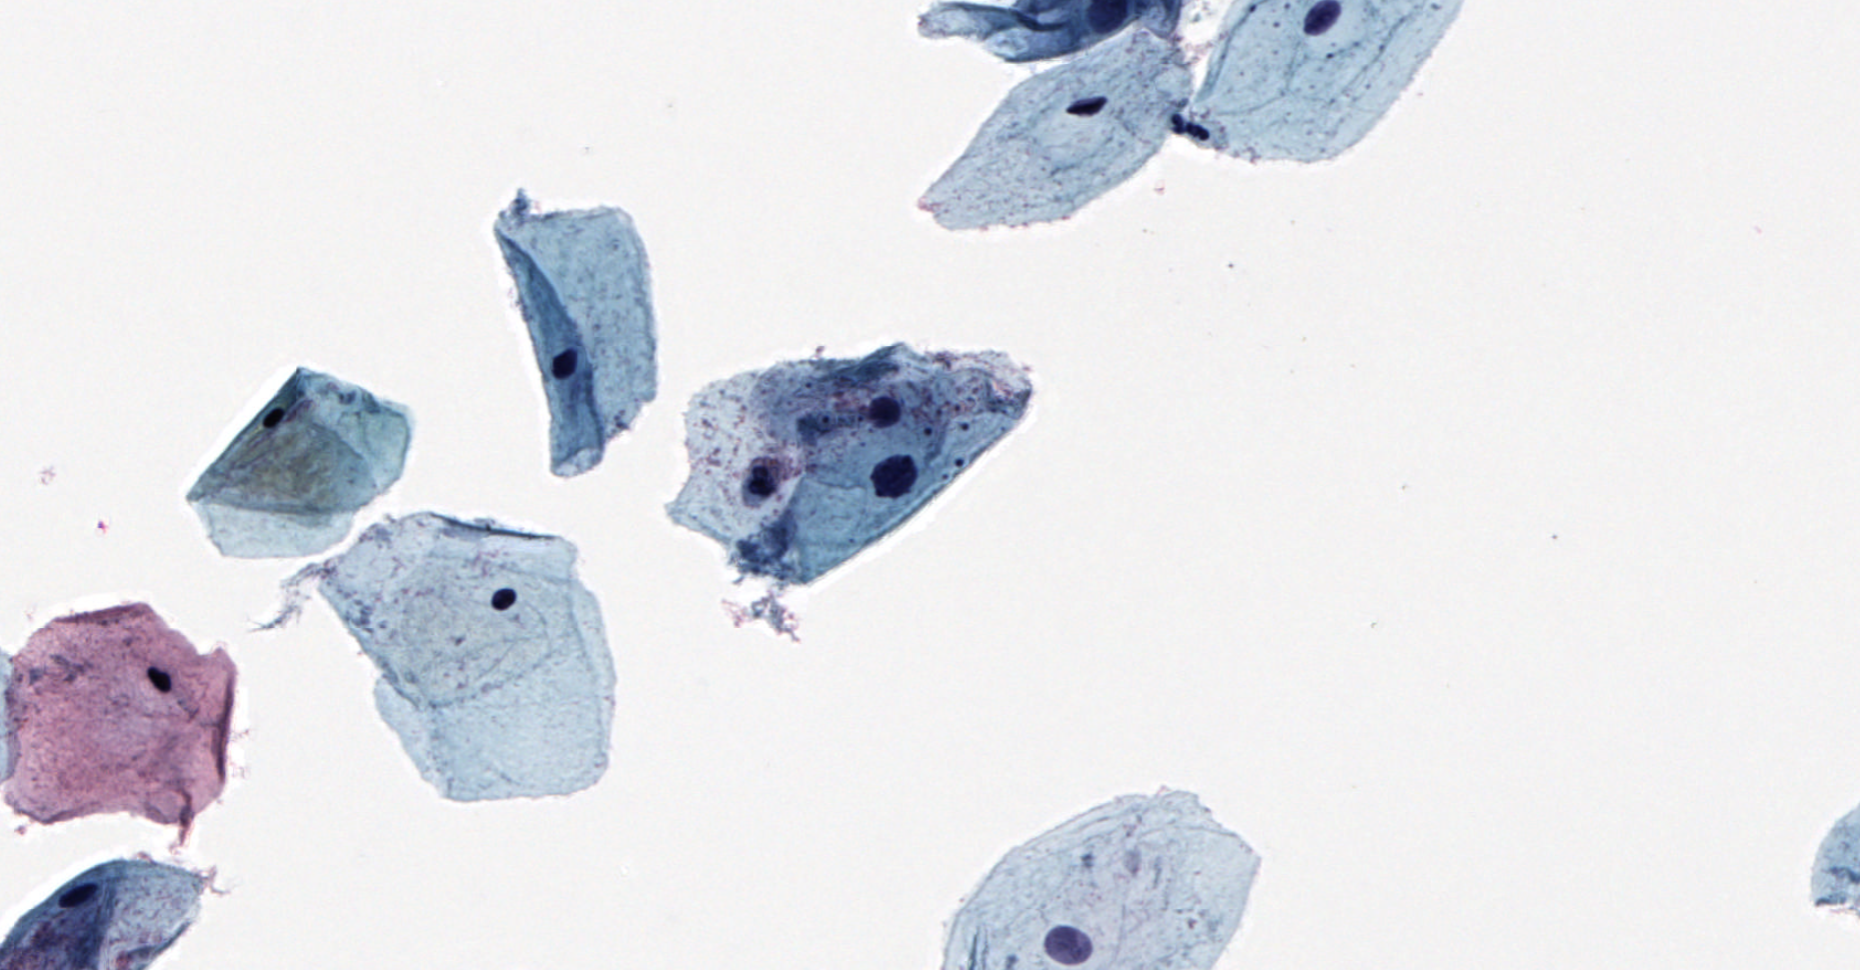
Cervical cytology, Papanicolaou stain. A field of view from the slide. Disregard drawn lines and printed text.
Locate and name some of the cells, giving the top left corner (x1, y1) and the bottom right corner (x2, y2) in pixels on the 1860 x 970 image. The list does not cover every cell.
- x1=295, y1=485, x2=664, y2=826: superficial squamous cell(s)
- x1=454, y1=191, x2=684, y2=478: intermediate squamous cell(s)
- x1=666, y1=300, x2=1059, y2=595: ASC-US
- x1=873, y1=764, x2=1323, y2=970: intermediate squamous cell(s)
- x1=879, y1=19, x2=1237, y2=251: superficial squamous cell(s)